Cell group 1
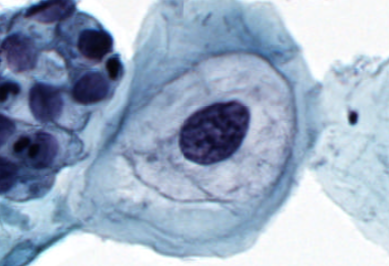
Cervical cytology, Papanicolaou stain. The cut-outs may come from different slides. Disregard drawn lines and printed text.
Interpretation: LSIL.
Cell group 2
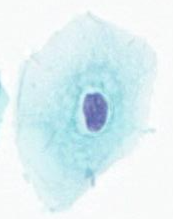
This shows intermediate squamous cell(s).
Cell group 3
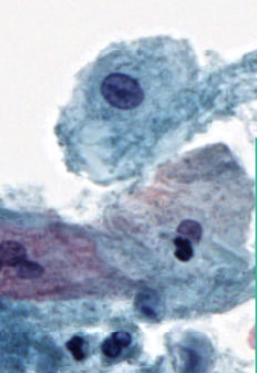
Gardnerella vaginalis.
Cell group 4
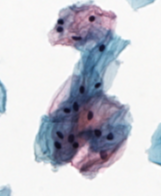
Interpretation: superficial squamous cell(s).
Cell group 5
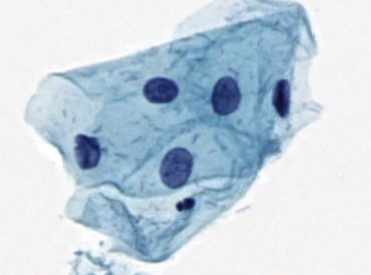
Intermediate squamous cell(s).
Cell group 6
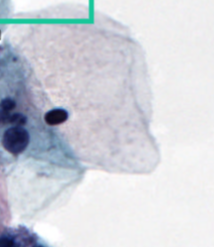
The finding here is superficial squamous cell(s).